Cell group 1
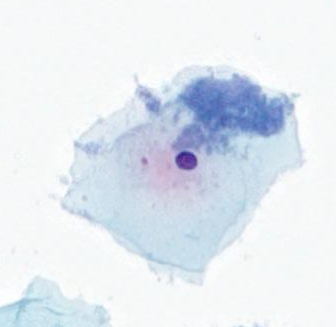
Cervical cytology, Papanicolaou stain.
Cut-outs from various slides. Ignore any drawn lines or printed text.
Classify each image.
Interpretation: superficial squamous cell(s).
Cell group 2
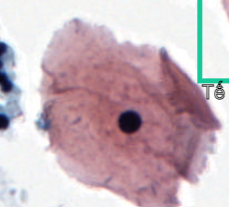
The finding here is superficial squamous cell(s).
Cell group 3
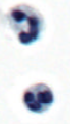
Interpretation: polymorphonuclear neutrophil(s).
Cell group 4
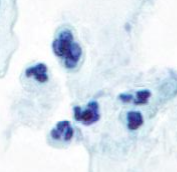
Polymorphonuclear neutrophil(s).
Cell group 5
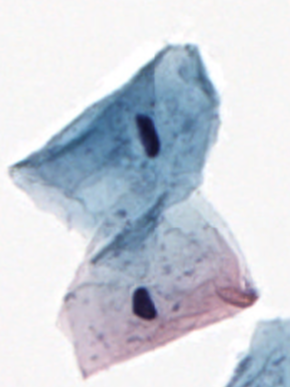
Seen here: superficial squamous cell(s) (category: normal cellular component).
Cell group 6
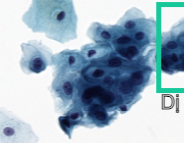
Seen here: low-grade squamous intraepithelial lesion (LSIL) (category: epithelial cell abnormality, squamous).
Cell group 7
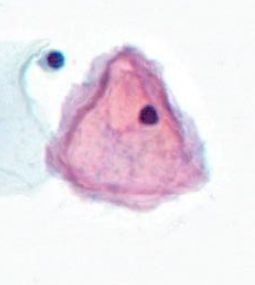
This shows superficial squamous cell(s).
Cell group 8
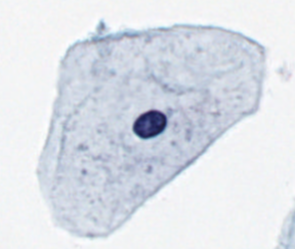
Superficial squamous cell(s). Category: normal cellular component.